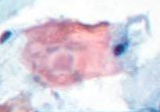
Pap test, light microscopy.
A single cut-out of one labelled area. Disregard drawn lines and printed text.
The finding here is superficial squamous cell(s).